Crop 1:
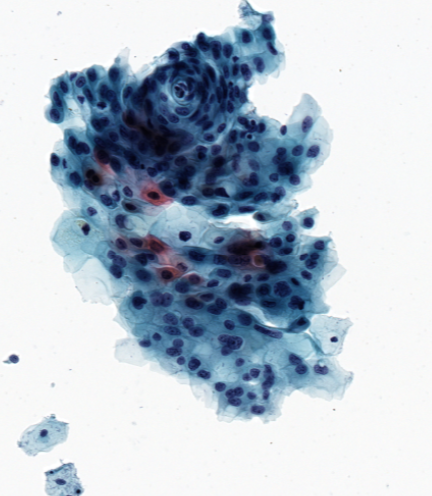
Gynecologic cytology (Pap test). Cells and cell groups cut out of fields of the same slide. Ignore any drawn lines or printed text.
{"finding": "LSIL", "category": "epithelial cell abnormality, squamous"}
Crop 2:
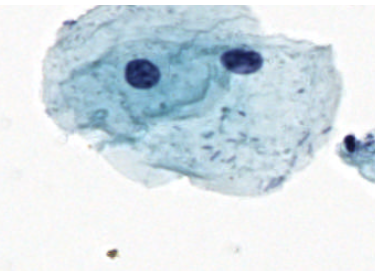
{"finding": "intermediate squamous cell(s)", "category": "normal cellular component"}
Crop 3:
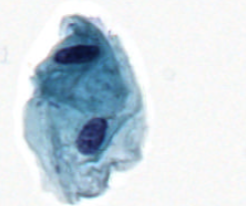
{"finding": "intermediate squamous cell(s)", "category": "normal cellular component"}
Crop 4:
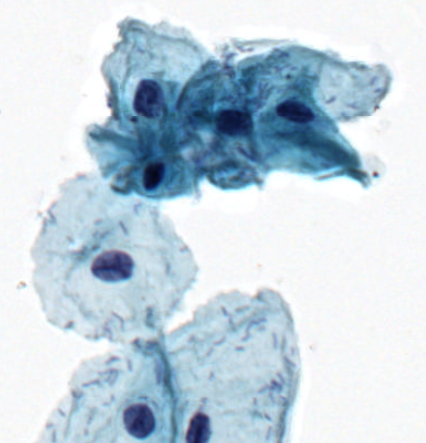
{"finding": "intermediate squamous cell(s)", "category": "normal cellular component"}
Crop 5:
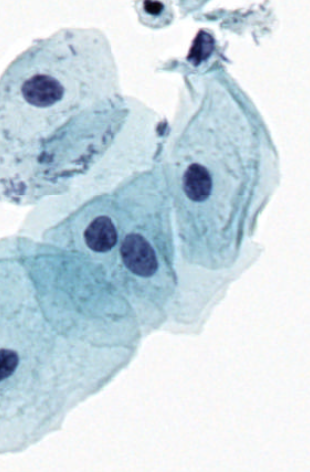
{"finding": "intermediate squamous cell(s)", "category": "normal cellular component"}
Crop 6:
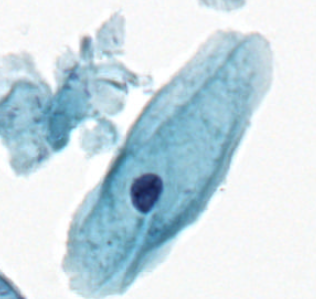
{"finding": "intermediate squamous cell(s)", "category": "normal cellular component"}